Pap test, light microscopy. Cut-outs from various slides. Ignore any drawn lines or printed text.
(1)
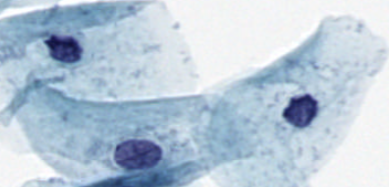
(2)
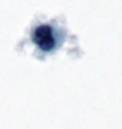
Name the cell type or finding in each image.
Image 1: intermediate squamous cell(s)
Image 2: polymorphonuclear neutrophil(s)